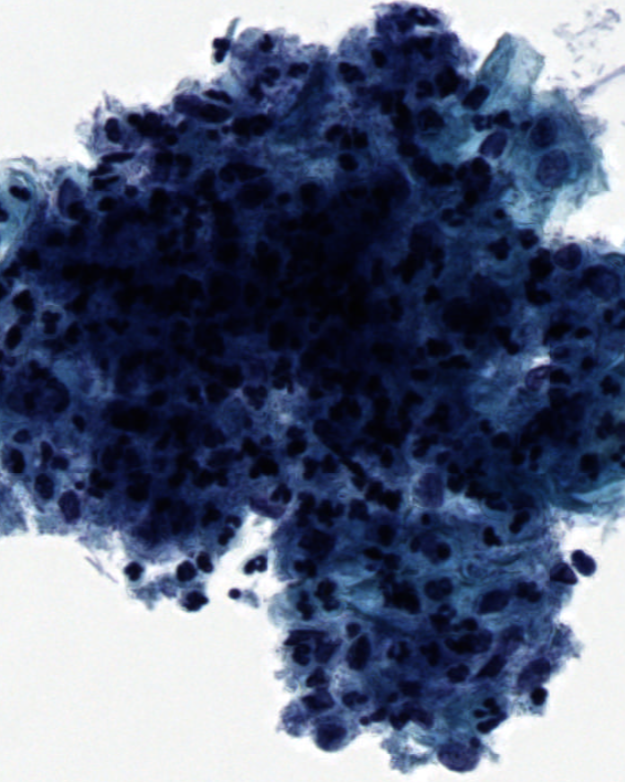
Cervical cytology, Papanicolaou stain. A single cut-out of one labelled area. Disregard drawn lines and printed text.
This shows polymorphonuclear neutrophil(s).